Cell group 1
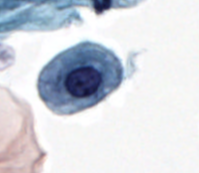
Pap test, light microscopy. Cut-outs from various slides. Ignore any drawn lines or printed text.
Finding: squamous metaplasia
Category: non-neoplastic finding
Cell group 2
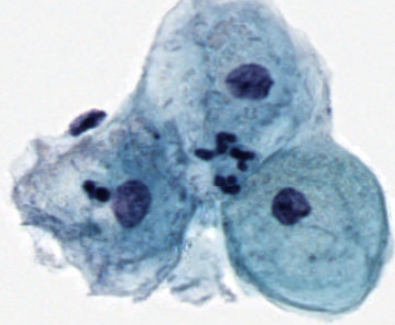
Finding: intermediate squamous cell(s)
Category: normal cellular component
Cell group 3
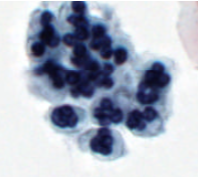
Finding: polymorphonuclear neutrophil(s)
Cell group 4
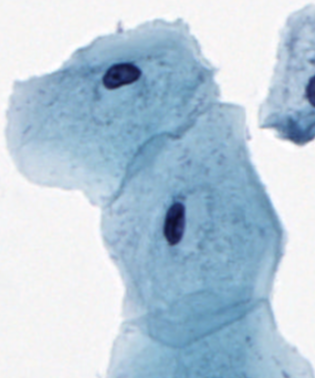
Finding: superficial squamous cell(s)
Category: normal cellular component